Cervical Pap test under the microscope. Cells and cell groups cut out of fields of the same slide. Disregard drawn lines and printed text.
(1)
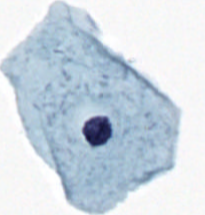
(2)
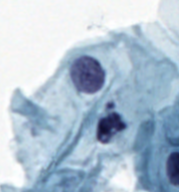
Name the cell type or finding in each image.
Image 1: intermediate squamous cell(s)
Image 2: intermediate squamous cell(s)